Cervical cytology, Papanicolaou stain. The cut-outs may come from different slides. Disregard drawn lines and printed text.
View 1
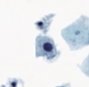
{"finding": "ASC-US", "category": "epithelial cell abnormality, squamous"}
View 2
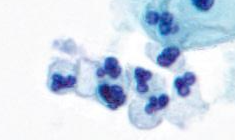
{"finding": "neutrophil(s)"}
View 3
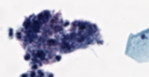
{"finding": "Gardnerella vaginalis", "category": "organism"}
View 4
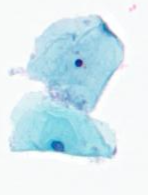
{"finding": "superficial squamous cell(s)", "category": "normal cellular component"}
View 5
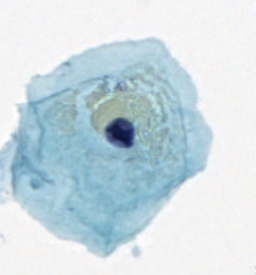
{"finding": "intermediate squamous cell(s)", "category": "normal cellular component"}
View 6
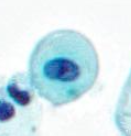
{"finding": "squamous metaplasia", "category": "non-neoplastic finding"}
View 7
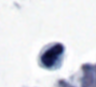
{"finding": "neutrophil(s)"}
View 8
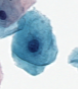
{"finding": "squamous metaplasia", "category": "non-neoplastic finding"}